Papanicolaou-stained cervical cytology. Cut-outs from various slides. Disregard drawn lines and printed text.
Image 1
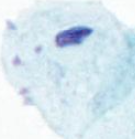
{"finding": "superficial squamous cell(s)", "category": "normal cellular component"}
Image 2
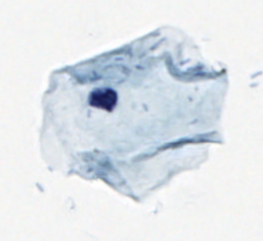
{"finding": "intermediate squamous cell(s)", "category": "normal cellular component"}